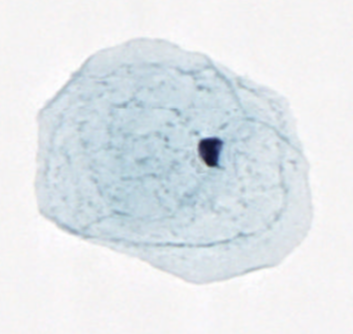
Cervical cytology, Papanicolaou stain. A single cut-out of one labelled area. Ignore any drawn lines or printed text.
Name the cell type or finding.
Read as superficial squamous cell(s).